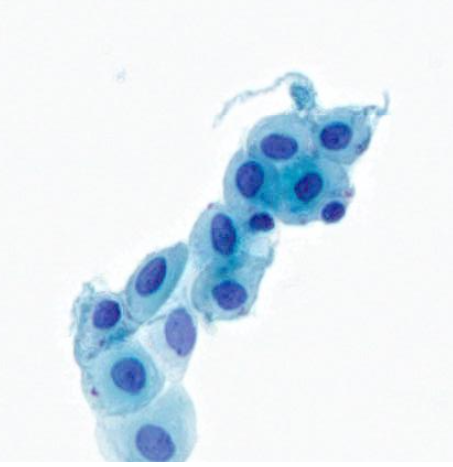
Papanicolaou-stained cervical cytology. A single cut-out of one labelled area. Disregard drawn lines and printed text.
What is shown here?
Squamous metaplasia.